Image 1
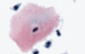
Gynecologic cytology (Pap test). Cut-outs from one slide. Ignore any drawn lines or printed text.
Superficial squamous cell(s). Category: normal cellular component.
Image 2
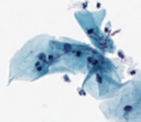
Interpretation: Candida spp.
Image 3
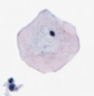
Superficial squamous cell(s).
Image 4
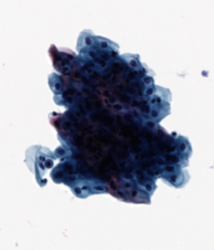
Intermediate squamous cell(s).
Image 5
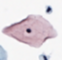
Superficial squamous cell(s). Category: normal cellular component.